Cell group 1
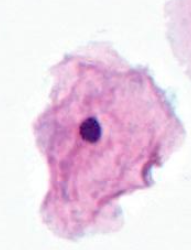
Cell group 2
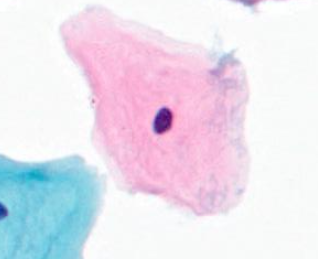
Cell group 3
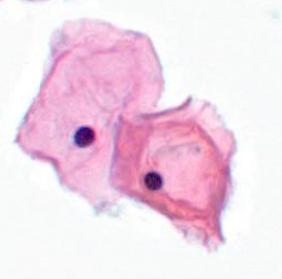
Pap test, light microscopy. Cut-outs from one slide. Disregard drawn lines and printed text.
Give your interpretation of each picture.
Cell group 1: superficial squamous cell(s)
Cell group 2: superficial squamous cell(s)
Cell group 3: superficial squamous cell(s)